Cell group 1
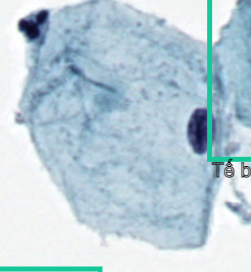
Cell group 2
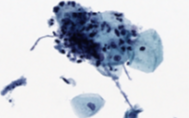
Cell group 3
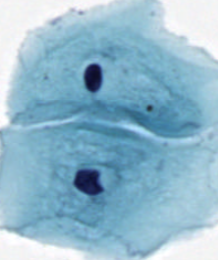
Papanicolaou-stained cervical cytology.
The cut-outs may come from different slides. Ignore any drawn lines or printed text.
Cell group 1: intermediate squamous cell(s)
Cell group 2: Candida spp.
Cell group 3: intermediate squamous cell(s)